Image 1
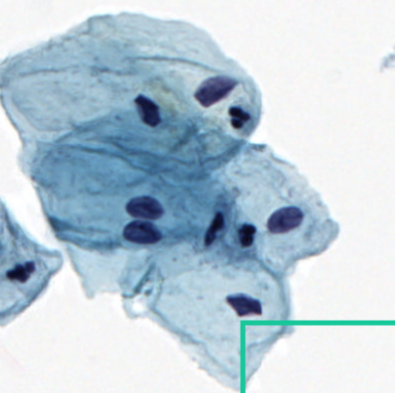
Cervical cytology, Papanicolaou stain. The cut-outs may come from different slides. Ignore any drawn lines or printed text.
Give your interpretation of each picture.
The finding here is intermediate squamous cell(s).
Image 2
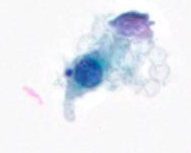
HSIL.
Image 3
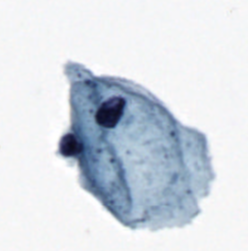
Seen here: intermediate squamous cell(s) (category: normal cellular component).